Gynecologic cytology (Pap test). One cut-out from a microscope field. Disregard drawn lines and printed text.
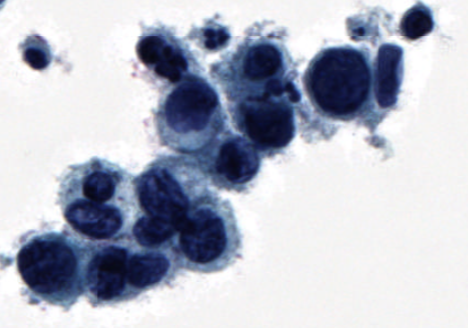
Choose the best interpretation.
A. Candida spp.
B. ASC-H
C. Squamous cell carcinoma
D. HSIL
B. ASC-H